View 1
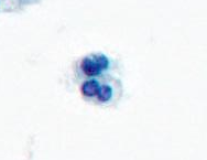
Papanicolaou-stained cervical cytology.
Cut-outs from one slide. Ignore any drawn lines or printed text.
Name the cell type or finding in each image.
Read as neutrophil(s).
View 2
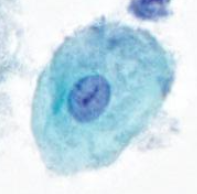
This shows squamous metaplasia.
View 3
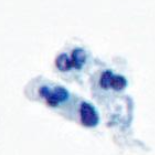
Neutrophil(s).
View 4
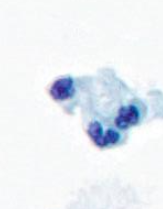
Read as neutrophil(s).
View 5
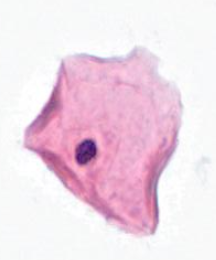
The finding here is superficial squamous cell(s).